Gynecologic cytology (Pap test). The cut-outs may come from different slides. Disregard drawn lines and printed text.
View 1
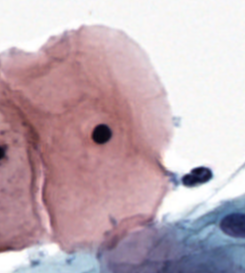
Finding: superficial squamous cell(s)
Category: normal cellular component
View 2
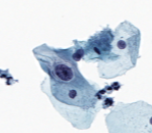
Finding: low-grade squamous intraepithelial lesion (LSIL)
Category: epithelial cell abnormality, squamous
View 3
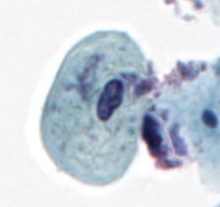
Finding: ASC-H
Category: epithelial cell abnormality, squamous